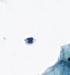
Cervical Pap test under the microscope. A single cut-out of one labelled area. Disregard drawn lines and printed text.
Read as neutrophil(s).